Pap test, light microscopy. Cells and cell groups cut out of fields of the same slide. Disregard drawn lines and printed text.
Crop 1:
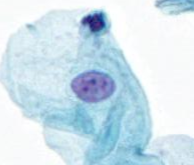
This shows intermediate squamous cell(s).
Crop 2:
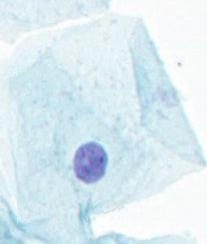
Interpretation: intermediate squamous cell(s).
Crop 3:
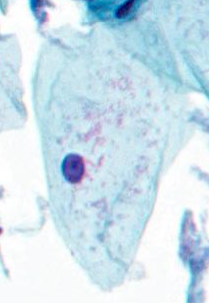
Superficial squamous cell(s).
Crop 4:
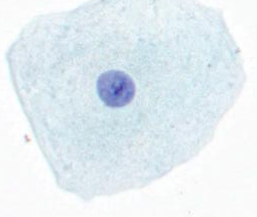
Read as intermediate squamous cell(s).
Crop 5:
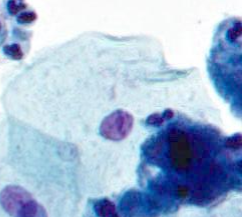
This shows intermediate squamous cell(s).